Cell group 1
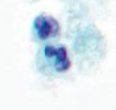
Pap test, light microscopy.
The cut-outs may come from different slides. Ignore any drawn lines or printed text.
Finding: polymorphonuclear neutrophil(s)
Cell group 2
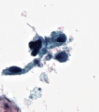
Finding: HSIL
Category: epithelial cell abnormality, squamous
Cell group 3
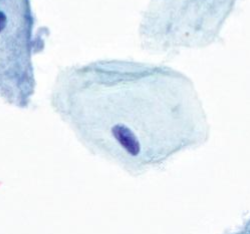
Finding: superficial squamous cell(s)
Category: normal cellular component
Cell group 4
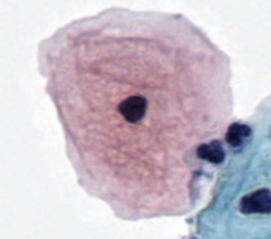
Finding: superficial squamous cell(s)
Category: normal cellular component
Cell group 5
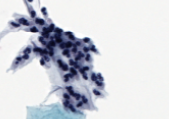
Finding: polymorphonuclear neutrophil(s)
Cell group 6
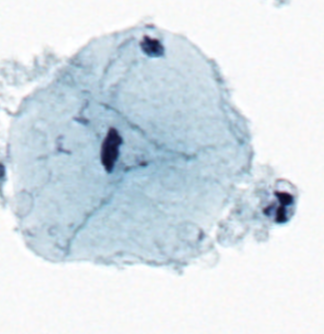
Finding: superficial squamous cell(s)
Category: normal cellular component
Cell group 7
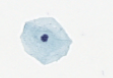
Finding: intermediate squamous cell(s)
Category: normal cellular component
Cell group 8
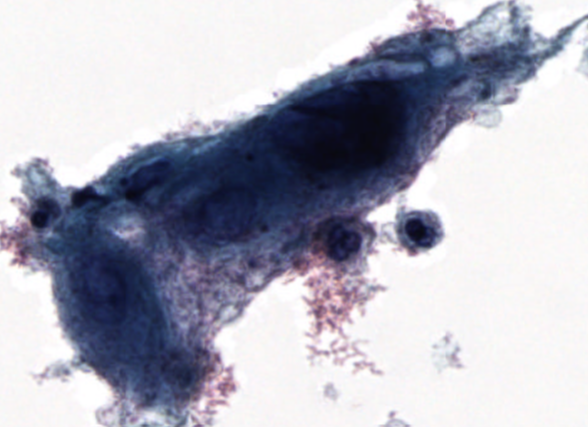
Finding: cell(s) infected with herpes simplex virus (HSV)
Category: organism